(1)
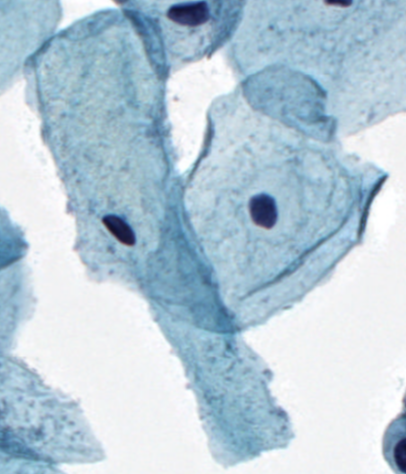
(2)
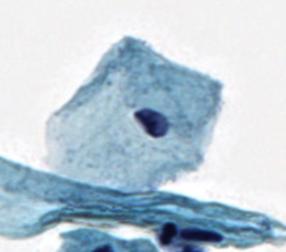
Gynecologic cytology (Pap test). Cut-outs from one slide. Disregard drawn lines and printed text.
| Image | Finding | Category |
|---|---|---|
| 1 | intermediate squamous cell(s) | normal cellular component |
| 2 | intermediate squamous cell(s) | normal cellular component |